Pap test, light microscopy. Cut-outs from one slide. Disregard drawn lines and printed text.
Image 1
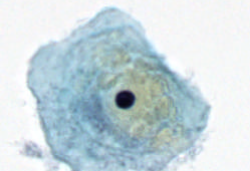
Superficial squamous cell(s).
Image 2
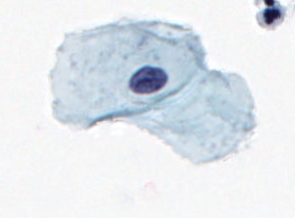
Intermediate squamous cell(s). Category: normal cellular component.
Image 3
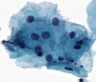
This shows intermediate squamous cell(s).
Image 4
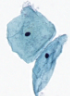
Read as superficial squamous cell(s).
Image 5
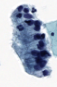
Endocervical cell(s). Category: normal cellular component.